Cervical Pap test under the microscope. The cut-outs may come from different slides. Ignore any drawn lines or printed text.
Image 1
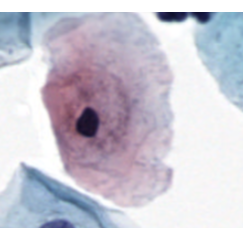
The finding here is superficial squamous cell(s).
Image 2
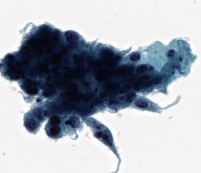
HSIL. Category: epithelial cell abnormality, squamous.
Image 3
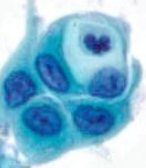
ASC-H. Category: epithelial cell abnormality, squamous.
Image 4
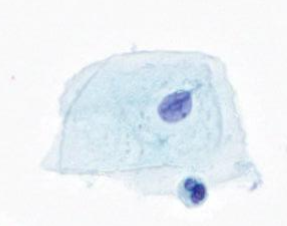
Intermediate squamous cell(s). Category: normal cellular component.
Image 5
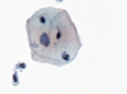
Intermediate squamous cell(s). Category: normal cellular component.
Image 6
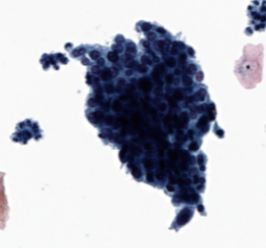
HSIL.
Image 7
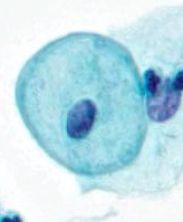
The finding here is squamous metaplasia.
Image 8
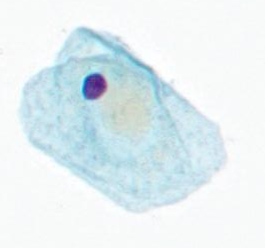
Superficial squamous cell(s).